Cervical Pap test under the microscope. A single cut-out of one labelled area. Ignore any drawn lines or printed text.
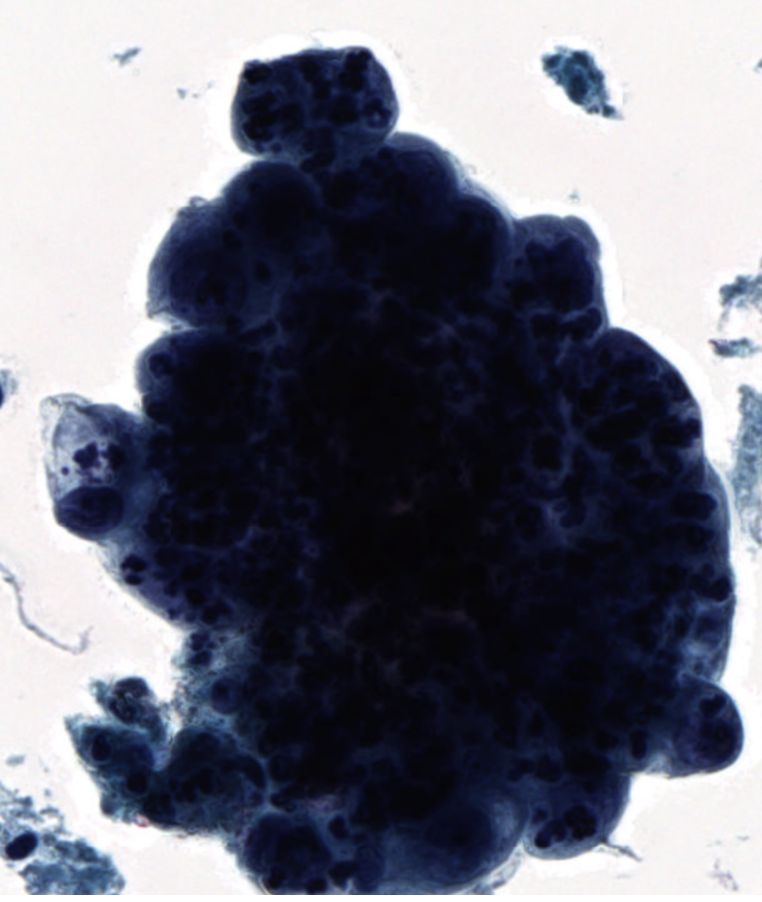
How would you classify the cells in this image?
Seen here: adenocarcinoma in situ (category: epithelial cell abnormality, glandular).